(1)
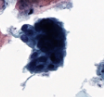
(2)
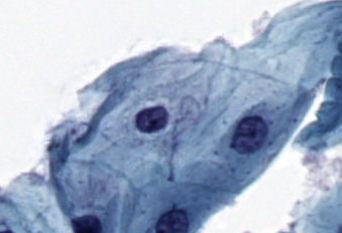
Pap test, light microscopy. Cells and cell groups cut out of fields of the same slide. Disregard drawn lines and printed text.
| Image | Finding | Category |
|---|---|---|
| 1 | endocervical glandular cell(s) | normal cellular component |
| 2 | intermediate squamous cell(s) | normal cellular component |